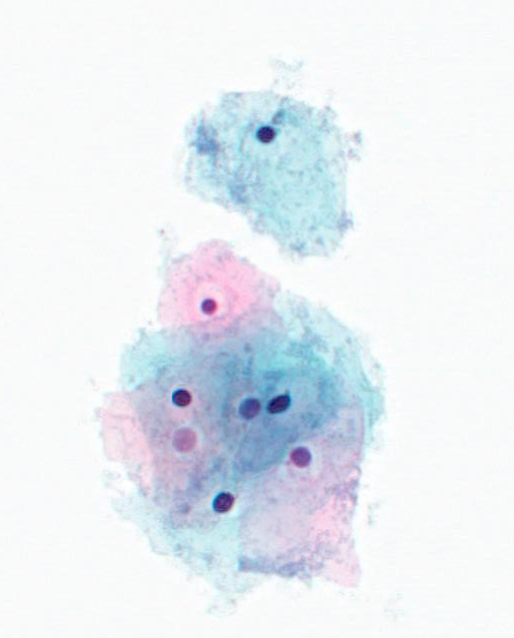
Gynecologic cytology (Pap test).
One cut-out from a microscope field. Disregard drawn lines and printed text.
Finding: superficial squamous cell(s)
Category: normal cellular component